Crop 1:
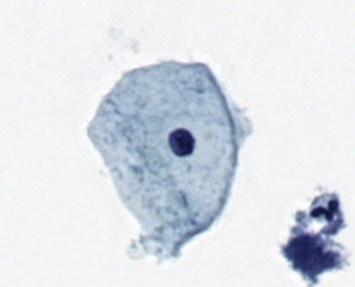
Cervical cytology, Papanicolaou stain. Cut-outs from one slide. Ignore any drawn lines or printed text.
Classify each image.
Read as superficial squamous cell(s).
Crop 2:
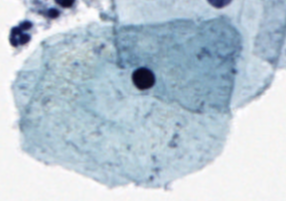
The finding here is superficial squamous cell(s).
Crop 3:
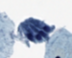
Read as endocervical cell(s).
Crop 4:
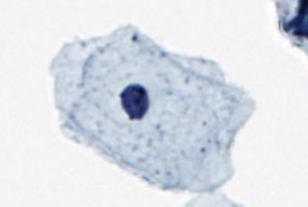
Superficial squamous cell(s).
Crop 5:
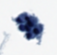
Seen here: endocervical cell(s) (category: normal cellular component).
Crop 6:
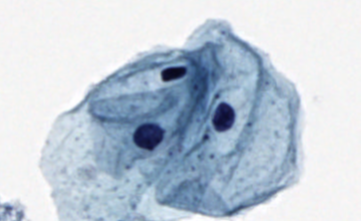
Interpretation: superficial squamous cell(s).